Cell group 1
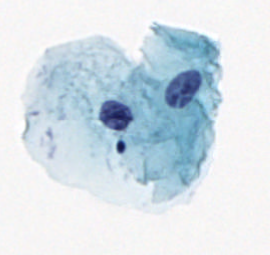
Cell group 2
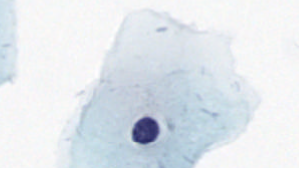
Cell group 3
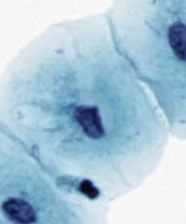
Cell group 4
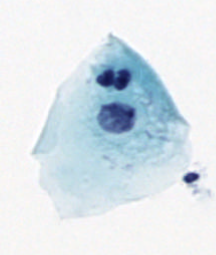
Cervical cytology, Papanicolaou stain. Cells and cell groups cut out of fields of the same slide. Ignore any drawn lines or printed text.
{"cell_group_1": "intermediate squamous cell(s)", "cell_group_2": "superficial squamous cell(s)", "cell_group_3": "intermediate squamous cell(s)", "cell_group_4": "intermediate squamous cell(s)"}